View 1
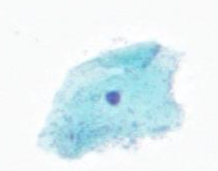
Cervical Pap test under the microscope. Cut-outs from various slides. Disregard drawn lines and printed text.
Trichomonas vaginalis. Category: organism.
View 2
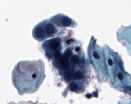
The finding here is endocervical cell(s).
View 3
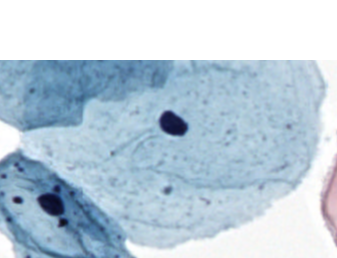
Interpretation: intermediate squamous cell(s).
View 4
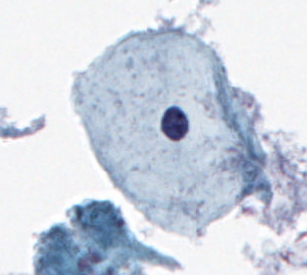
Seen here: intermediate squamous cell(s) (category: normal cellular component).
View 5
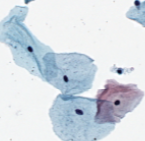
Superficial squamous cell(s).
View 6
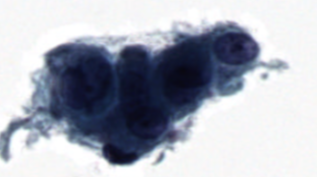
This shows parabasal cell(s).
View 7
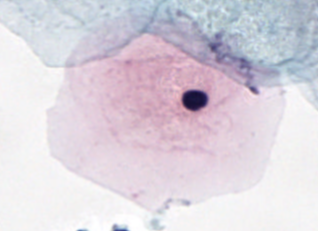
The finding here is superficial squamous cell(s).
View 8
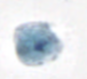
Trichomonas vaginalis. Category: organism.